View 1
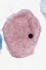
Cervical cytology, Papanicolaou stain.
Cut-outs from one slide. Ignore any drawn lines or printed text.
Superficial squamous cell(s). Category: normal cellular component.
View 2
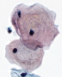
Seen here: superficial squamous cell(s) (category: normal cellular component).
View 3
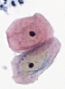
This shows superficial squamous cell(s).